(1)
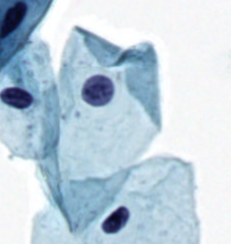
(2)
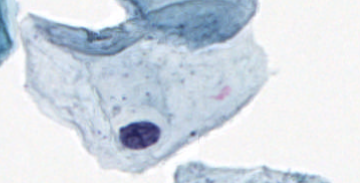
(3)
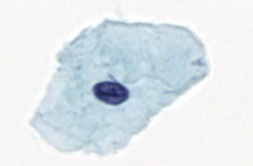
Pap test, light microscopy.
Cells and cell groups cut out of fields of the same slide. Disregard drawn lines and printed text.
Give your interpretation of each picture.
Image 1: intermediate squamous cell(s)
Image 2: intermediate squamous cell(s)
Image 3: intermediate squamous cell(s)